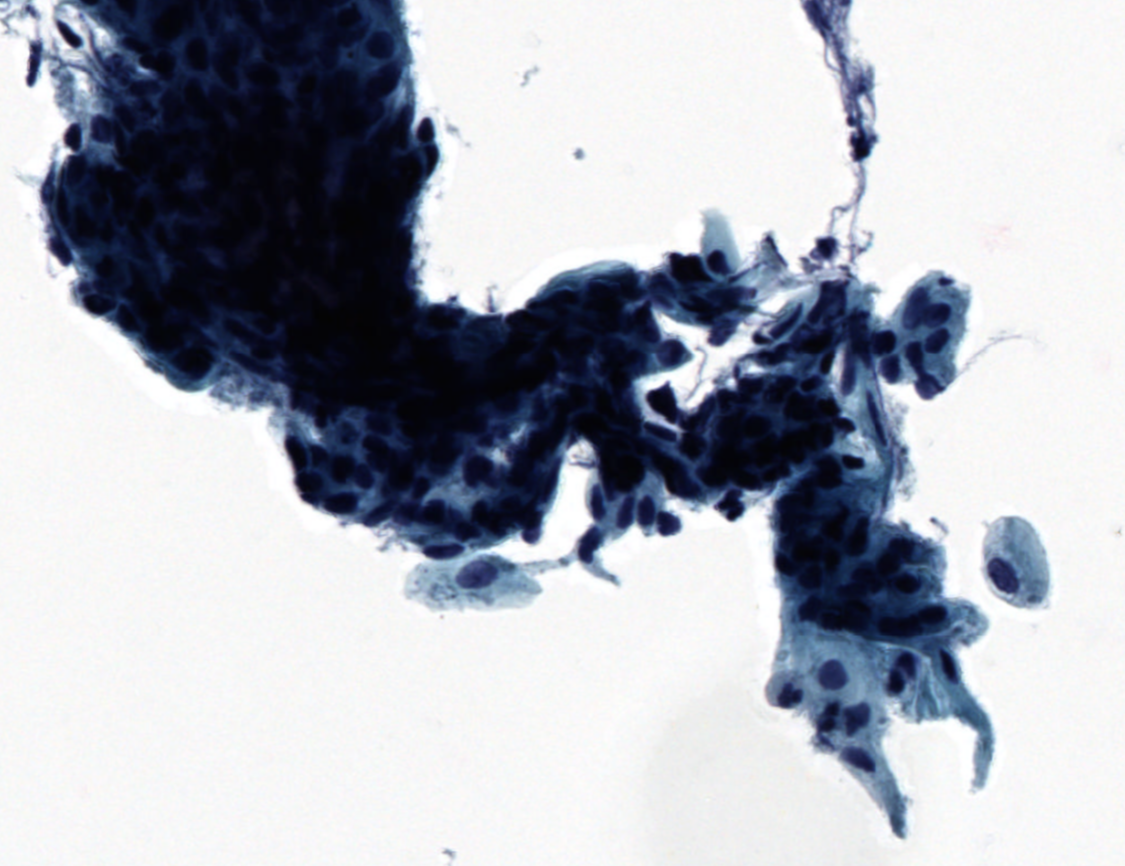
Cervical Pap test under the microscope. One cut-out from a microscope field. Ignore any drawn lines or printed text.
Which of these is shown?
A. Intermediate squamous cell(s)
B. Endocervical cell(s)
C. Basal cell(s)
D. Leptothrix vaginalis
B. Endocervical cell(s)